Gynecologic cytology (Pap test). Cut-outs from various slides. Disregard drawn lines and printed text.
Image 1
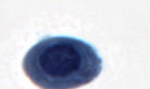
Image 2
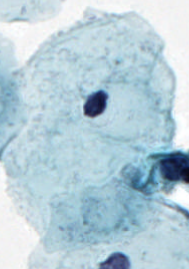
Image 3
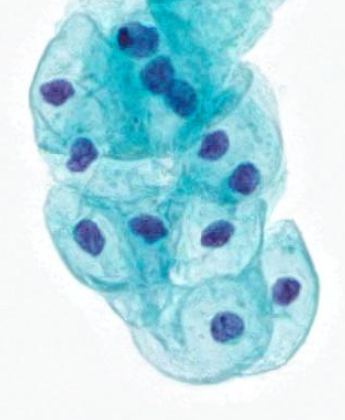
Image 1: parabasal cell(s)
Image 2: intermediate squamous cell(s)
Image 3: atypical squamous cells of undetermined significance (ASC-US)